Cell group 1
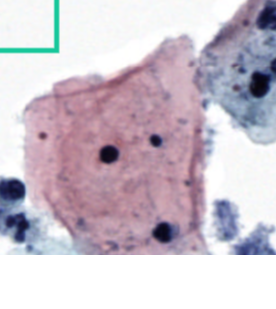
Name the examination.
Cervical Pap test under the microscope.
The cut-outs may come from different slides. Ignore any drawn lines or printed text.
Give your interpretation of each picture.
Seen here: superficial squamous cell(s) (category: normal cellular component).
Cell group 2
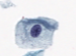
Gardnerella vaginalis. Category: organism.